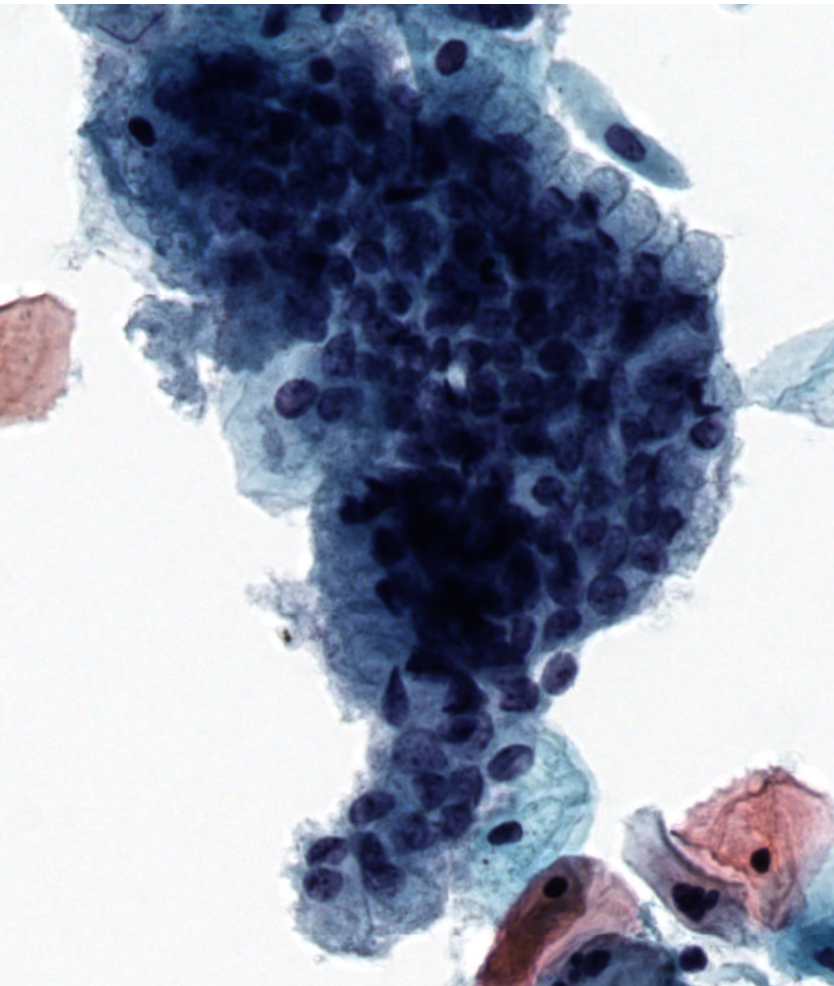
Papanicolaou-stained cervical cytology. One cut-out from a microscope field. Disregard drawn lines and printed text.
Read as endocervical glandular cell(s).